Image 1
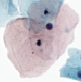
Papanicolaou-stained cervical cytology.
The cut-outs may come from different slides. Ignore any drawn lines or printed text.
{"finding": "superficial squamous cell(s)", "category": "normal cellular component"}
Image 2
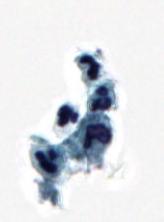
{"finding": "neutrophil(s)"}
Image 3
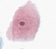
{"finding": "squamous cell(s) with repair", "category": "non-neoplastic finding"}
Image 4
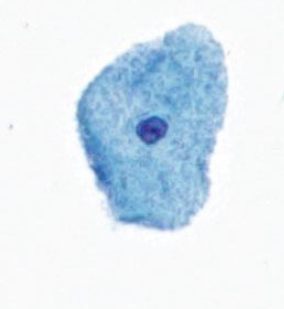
{"finding": "Gardnerella vaginalis", "category": "organism"}
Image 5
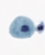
{"finding": "parabasal cell(s)", "category": "normal cellular component"}
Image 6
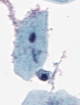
{"finding": "intermediate squamous cell(s)", "category": "normal cellular component"}